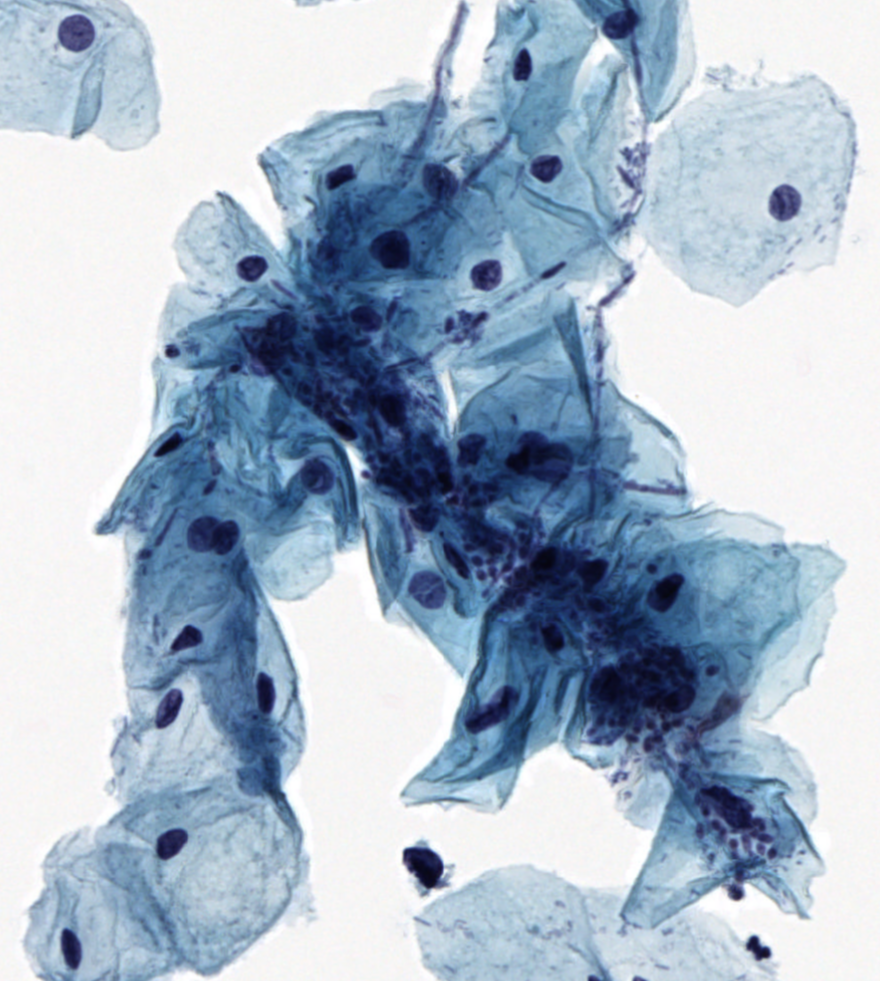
Papanicolaou-stained cervical cytology.
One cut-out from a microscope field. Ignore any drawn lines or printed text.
Fungal organisms morphologically consistent with Candida spp.